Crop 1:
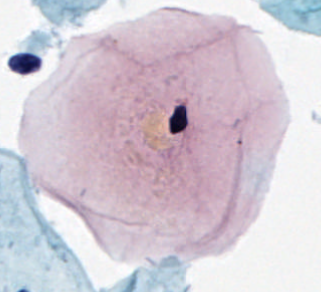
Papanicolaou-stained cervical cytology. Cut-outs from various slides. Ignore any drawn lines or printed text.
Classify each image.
Interpretation: superficial squamous cell(s).
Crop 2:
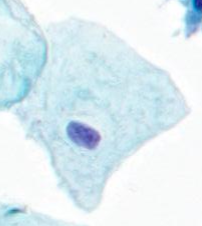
Intermediate squamous cell(s).
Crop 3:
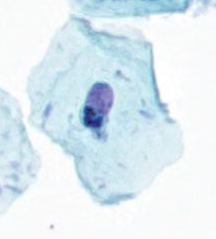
This shows intermediate squamous cell(s).
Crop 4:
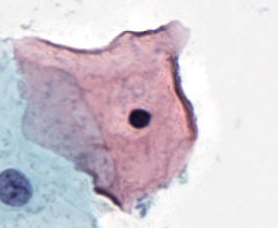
This shows superficial squamous cell(s).
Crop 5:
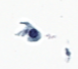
Squamous metaplasia.